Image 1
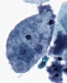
Cervical cytology, Papanicolaou stain.
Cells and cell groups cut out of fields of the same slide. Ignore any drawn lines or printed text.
Interpretation: Gardnerella vaginalis (shift in flora suggestive of bacterial vaginosis).
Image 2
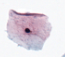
This shows superficial squamous cell(s).
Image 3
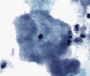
Seen here: Gardnerella vaginalis (shift in flora suggestive of bacterial vaginosis) (category: organism).
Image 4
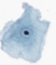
Superficial squamous cell(s).